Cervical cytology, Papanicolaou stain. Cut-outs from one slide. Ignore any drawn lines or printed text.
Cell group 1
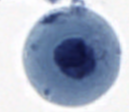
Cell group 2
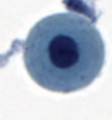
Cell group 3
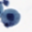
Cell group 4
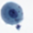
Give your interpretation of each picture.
Cell group 1: parabasal cell(s)
Cell group 2: parabasal cell(s)
Cell group 3: parabasal cell(s)
Cell group 4: parabasal cell(s)